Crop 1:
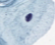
Cervical cytology, Papanicolaou stain.
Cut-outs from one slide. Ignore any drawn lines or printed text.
{"finding": "intermediate squamous cell(s)", "category": "normal cellular component"}
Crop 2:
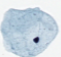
{"finding": "superficial squamous cell(s)", "category": "normal cellular component"}
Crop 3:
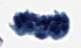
{"finding": "endocervical cell(s)", "category": "normal cellular component"}
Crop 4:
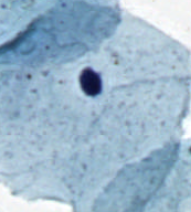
{"finding": "superficial squamous cell(s)", "category": "normal cellular component"}
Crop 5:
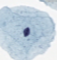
{"finding": "superficial squamous cell(s)", "category": "normal cellular component"}
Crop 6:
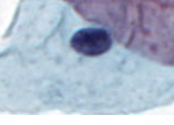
{"finding": "intermediate squamous cell(s)", "category": "normal cellular component"}